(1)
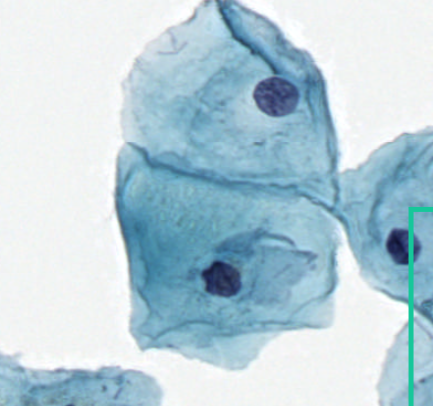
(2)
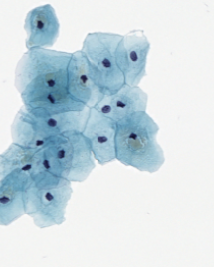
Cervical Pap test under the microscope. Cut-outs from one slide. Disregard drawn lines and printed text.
Image 1: intermediate squamous cell(s)
Image 2: intermediate squamous cell(s)